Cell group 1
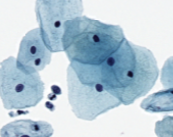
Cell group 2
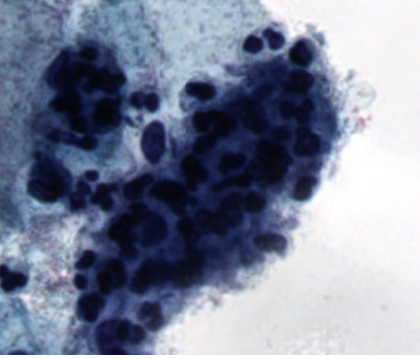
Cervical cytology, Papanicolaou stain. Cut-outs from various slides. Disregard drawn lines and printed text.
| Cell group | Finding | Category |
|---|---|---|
| 1 | intermediate squamous cell(s) | normal cellular component |
| 2 | adenocarcinoma in situ | epithelial cell abnormality, glandular |